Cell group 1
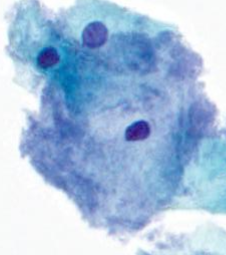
Cervical cytology, Papanicolaou stain.
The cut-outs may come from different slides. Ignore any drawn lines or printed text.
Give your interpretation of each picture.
Gardnerella vaginalis. Category: organism.
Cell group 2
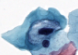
LSIL. Category: epithelial cell abnormality, squamous.